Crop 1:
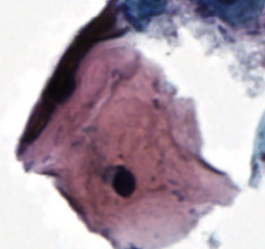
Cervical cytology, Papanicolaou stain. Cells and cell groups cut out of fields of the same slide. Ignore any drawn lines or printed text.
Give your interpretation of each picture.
Interpretation: superficial squamous cell(s).
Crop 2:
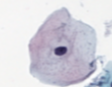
Seen here: superficial squamous cell(s) (category: normal cellular component).
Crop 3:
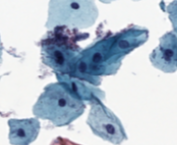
Read as intermediate squamous cell(s).
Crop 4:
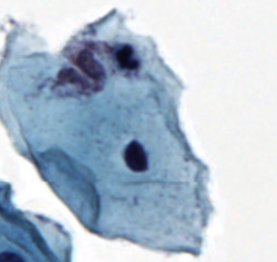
Superficial squamous cell(s).
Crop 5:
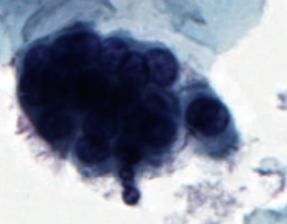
Endometrial cells.